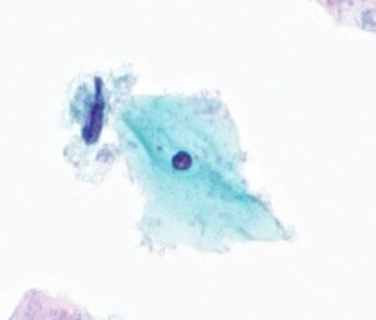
Pap test, light microscopy.
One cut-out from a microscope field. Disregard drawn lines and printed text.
This shows superficial squamous cell(s).